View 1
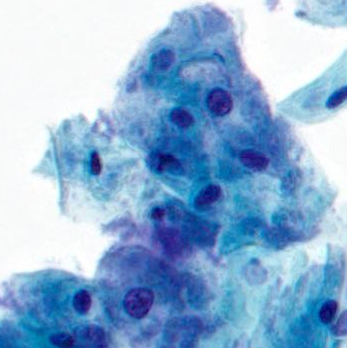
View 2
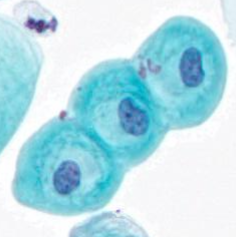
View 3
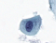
Cervical Pap test under the microscope.
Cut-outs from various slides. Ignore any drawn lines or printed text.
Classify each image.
View 1: Gardnerella vaginalis
View 2: squamous metaplasia
View 3: parabasal cell(s)